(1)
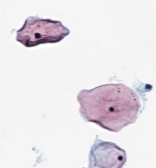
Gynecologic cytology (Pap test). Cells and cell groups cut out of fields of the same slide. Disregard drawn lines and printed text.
This shows superficial squamous cell(s).
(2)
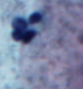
The finding here is polymorphonuclear neutrophil(s).
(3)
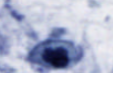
Read as polymorphonuclear neutrophil(s).
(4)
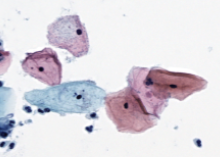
Superficial squamous cell(s). Category: normal cellular component.